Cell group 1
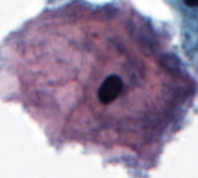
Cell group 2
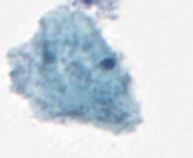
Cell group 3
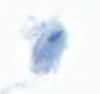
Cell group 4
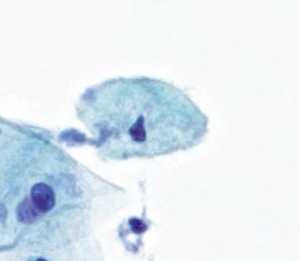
Gynecologic cytology (Pap test).
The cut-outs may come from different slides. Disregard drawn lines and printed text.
Cell group 1: superficial squamous cell(s)
Cell group 2: Gardnerella vaginalis (shift in flora suggestive of bacterial vaginosis)
Cell group 3: Trichomonas vaginalis
Cell group 4: superficial squamous cell(s)